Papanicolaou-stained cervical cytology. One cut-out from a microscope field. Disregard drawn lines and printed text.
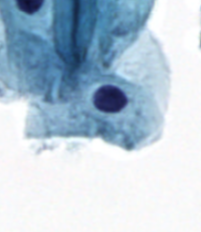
Seen here: intermediate squamous cell(s) (category: normal cellular component).